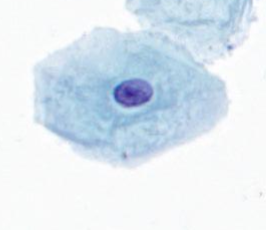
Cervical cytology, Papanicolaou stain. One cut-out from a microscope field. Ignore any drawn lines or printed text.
Squamous cell(s) with a perinuclear halo.